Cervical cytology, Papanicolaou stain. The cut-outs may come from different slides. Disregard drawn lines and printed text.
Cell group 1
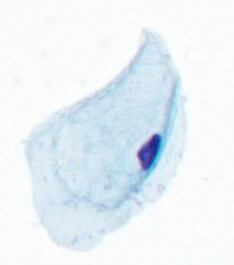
Seen here: superficial squamous cell(s) (category: normal cellular component).
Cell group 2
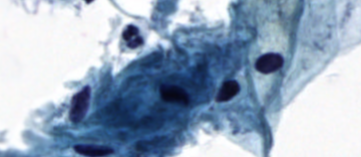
The finding here is intermediate squamous cell(s).
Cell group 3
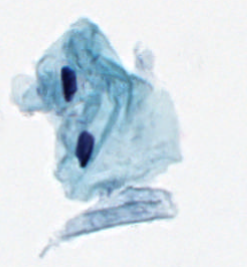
Read as squamous cell(s) with repair.